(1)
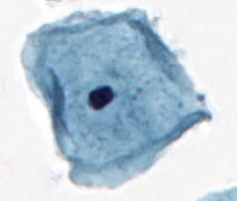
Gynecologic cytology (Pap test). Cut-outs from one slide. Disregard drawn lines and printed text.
Finding: intermediate squamous cell(s)
Category: normal cellular component
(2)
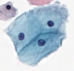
Finding: intermediate squamous cell(s)
Category: normal cellular component
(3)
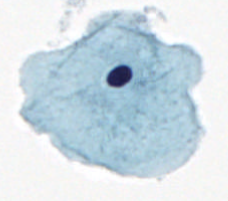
Finding: superficial squamous cell(s)
Category: normal cellular component
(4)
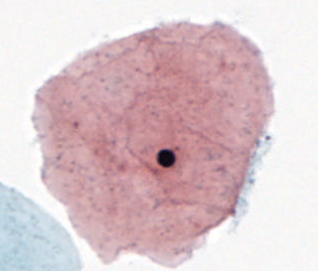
Finding: superficial squamous cell(s)
Category: normal cellular component
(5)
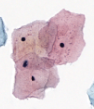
Finding: superficial squamous cell(s)
Category: normal cellular component
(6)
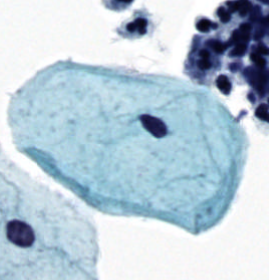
Finding: superficial squamous cell(s)
Category: normal cellular component
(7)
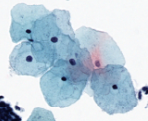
Finding: superficial squamous cell(s)
Category: normal cellular component
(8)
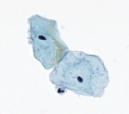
Finding: superficial squamous cell(s)
Category: normal cellular component